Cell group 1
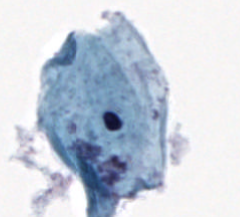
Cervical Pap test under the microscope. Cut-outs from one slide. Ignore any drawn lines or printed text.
Superficial squamous cell(s).
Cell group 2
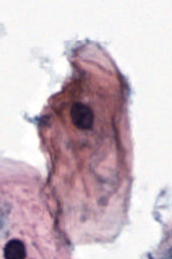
The finding here is superficial squamous cell(s).
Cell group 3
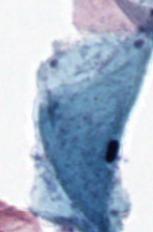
Read as intermediate squamous cell(s).